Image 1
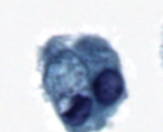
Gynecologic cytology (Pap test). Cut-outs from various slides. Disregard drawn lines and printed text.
Seen here: endocervical glandular cell(s) (category: normal cellular component).
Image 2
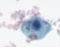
Seen here: parabasal cell(s) (category: normal cellular component).
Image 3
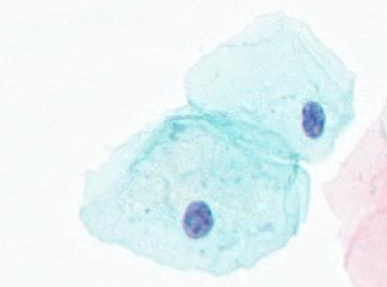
Interpretation: intermediate squamous cell(s).
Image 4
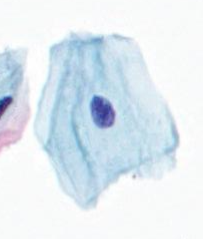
Read as intermediate squamous cell(s).